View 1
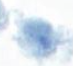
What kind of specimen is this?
Pap test, light microscopy.
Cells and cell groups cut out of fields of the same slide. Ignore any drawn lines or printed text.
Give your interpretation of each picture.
Read as Trichomonas vaginalis.
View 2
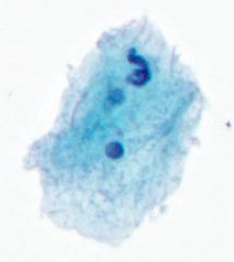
Seen here: superficial squamous cell(s) (category: normal cellular component).
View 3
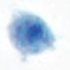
Trichomonas vaginalis. Category: organism.
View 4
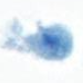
Interpretation: Trichomonas vaginalis.
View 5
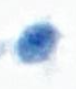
This shows Trichomonas vaginalis.
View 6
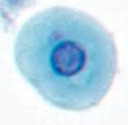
Squamous metaplasia. Category: non-neoplastic finding.
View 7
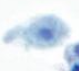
Trichomonas vaginalis.
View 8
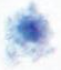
Trichomonas vaginalis.